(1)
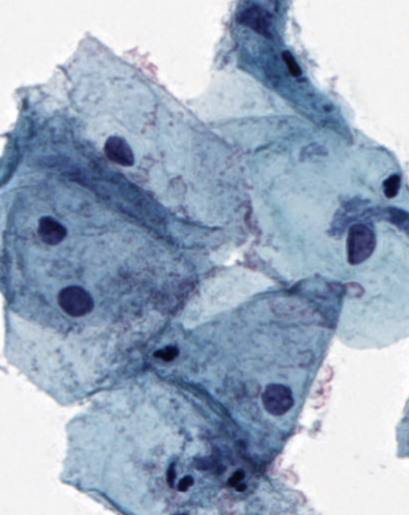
Pap test, light microscopy.
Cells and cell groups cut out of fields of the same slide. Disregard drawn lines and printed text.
Finding: shift in flora suggestive of bacterial vaginosis
Category: organism
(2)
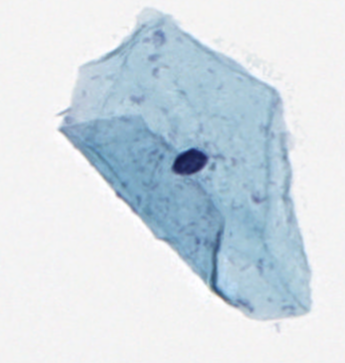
Finding: intermediate squamous cell(s)
Category: normal cellular component
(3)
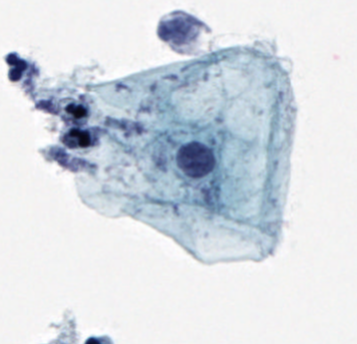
Finding: intermediate squamous cell(s)
Category: normal cellular component
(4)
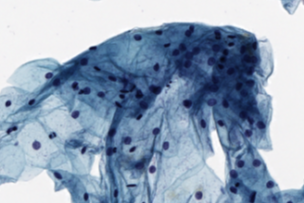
Finding: intermediate squamous cell(s)
Category: normal cellular component
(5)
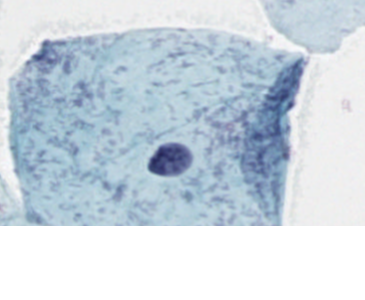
Finding: intermediate squamous cell(s)
Category: normal cellular component